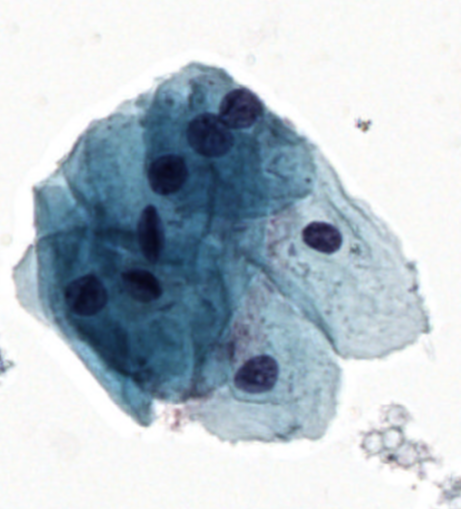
Cervical cytology, Papanicolaou stain.
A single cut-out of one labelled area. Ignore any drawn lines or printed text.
Finding: intermediate squamous cell(s)
Category: normal cellular component